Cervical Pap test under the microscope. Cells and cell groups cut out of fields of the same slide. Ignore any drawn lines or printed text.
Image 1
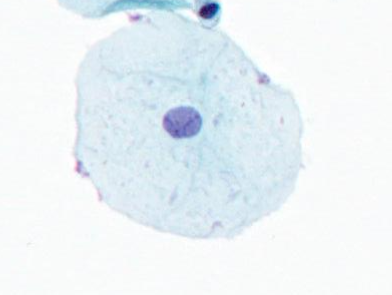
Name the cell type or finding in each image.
Intermediate squamous cell(s). Category: normal cellular component.
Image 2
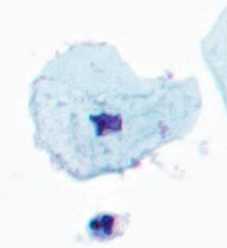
Intermediate squamous cell(s). Category: normal cellular component.
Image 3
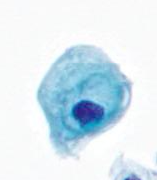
Squamous metaplasia. Category: non-neoplastic finding.
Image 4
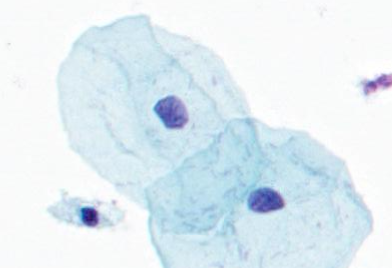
Intermediate squamous cell(s). Category: normal cellular component.
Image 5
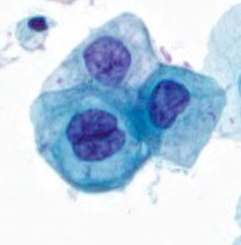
This shows LSIL.